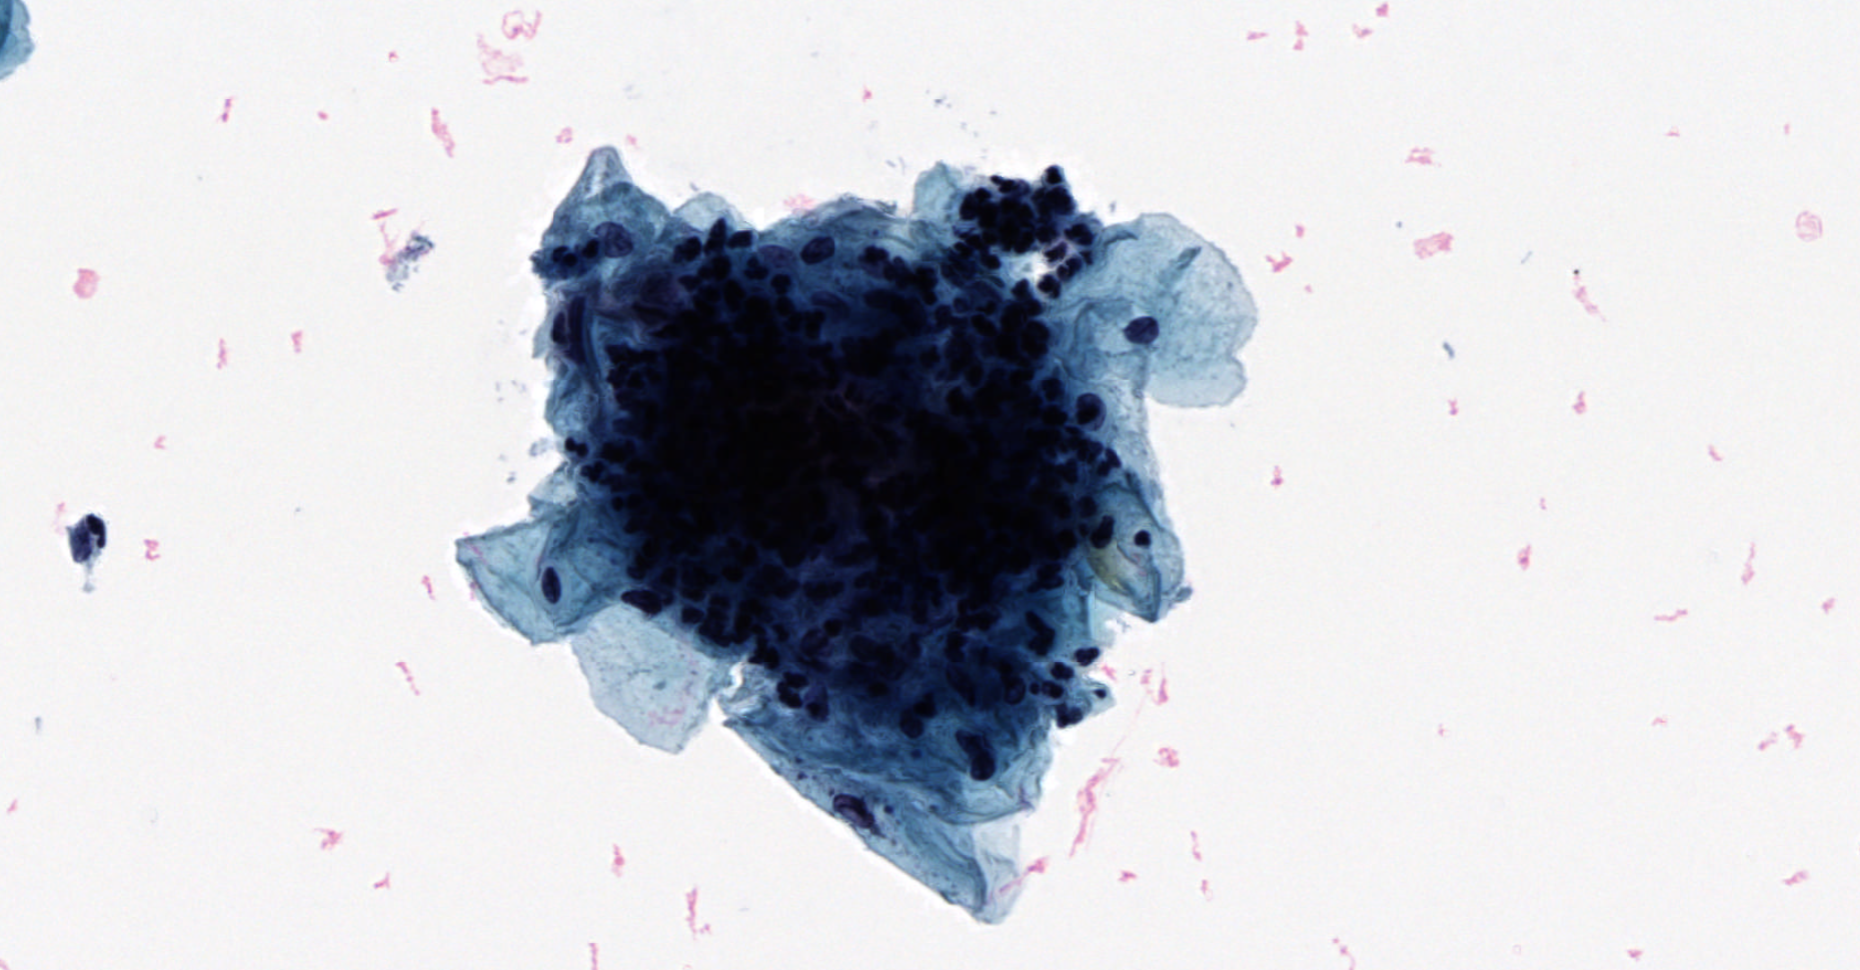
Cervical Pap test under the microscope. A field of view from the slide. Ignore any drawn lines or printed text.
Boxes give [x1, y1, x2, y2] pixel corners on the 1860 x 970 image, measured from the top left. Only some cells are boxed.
1. Atypical squamous cells, cannot exclude HSIL (ASC-H): [380, 101, 1379, 954]